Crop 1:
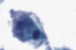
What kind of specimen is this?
Gynecologic cytology (Pap test).
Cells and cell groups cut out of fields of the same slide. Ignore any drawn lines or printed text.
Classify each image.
The finding here is Gardnerella vaginalis (shift in flora suggestive of bacterial vaginosis).
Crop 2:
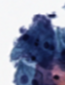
This shows Gardnerella vaginalis (shift in flora suggestive of bacterial vaginosis).
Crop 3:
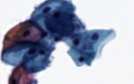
Seen here: Gardnerella vaginalis (shift in flora suggestive of bacterial vaginosis) (category: organism).
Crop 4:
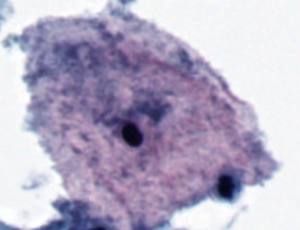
Interpretation: Gardnerella vaginalis (shift in flora suggestive of bacterial vaginosis).